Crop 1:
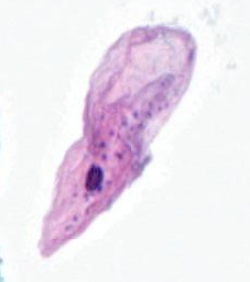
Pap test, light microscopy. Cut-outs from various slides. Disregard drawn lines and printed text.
{"finding": "superficial squamous cell(s)", "category": "normal cellular component"}
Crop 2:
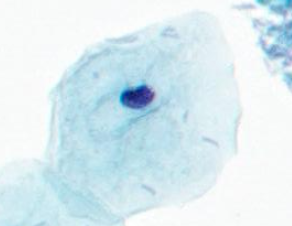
{"finding": "superficial squamous cell(s)", "category": "normal cellular component"}
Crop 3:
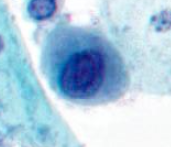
{"finding": "ASC-H", "category": "epithelial cell abnormality, squamous"}
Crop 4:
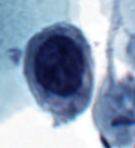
{"finding": "HSIL", "category": "epithelial cell abnormality, squamous"}
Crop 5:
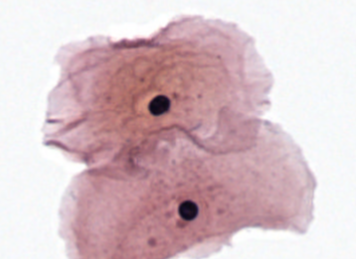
{"finding": "superficial squamous cell(s)", "category": "normal cellular component"}
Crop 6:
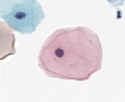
{"finding": "superficial squamous cell(s)", "category": "normal cellular component"}